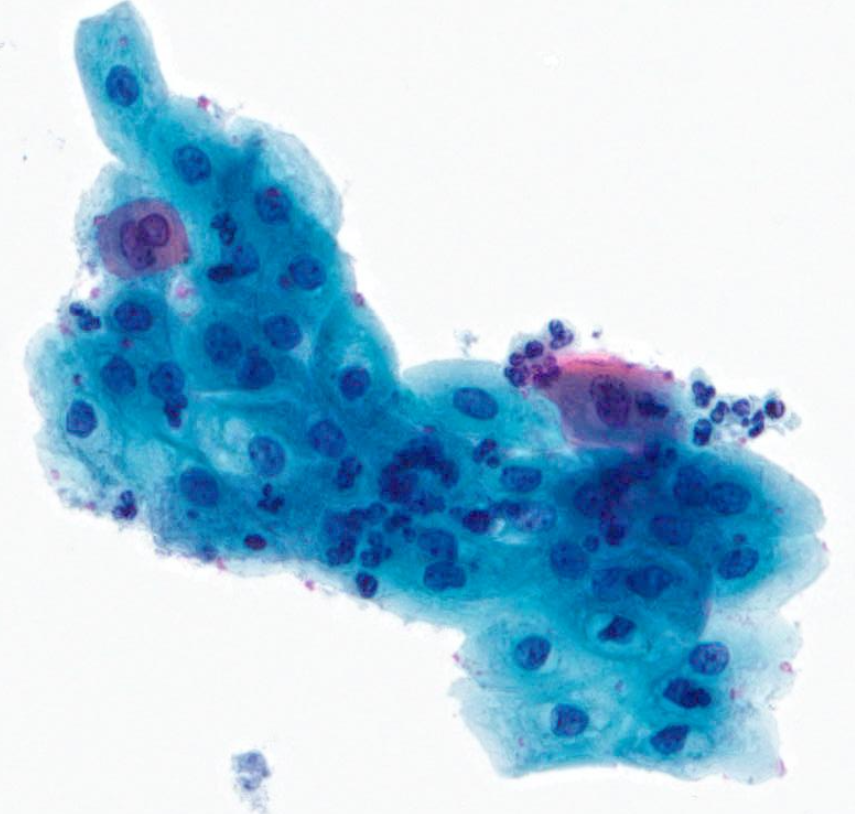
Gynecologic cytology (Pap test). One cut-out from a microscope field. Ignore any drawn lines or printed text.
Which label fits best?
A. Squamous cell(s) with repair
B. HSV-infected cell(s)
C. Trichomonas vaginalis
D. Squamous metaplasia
A. Squamous cell(s) with repair